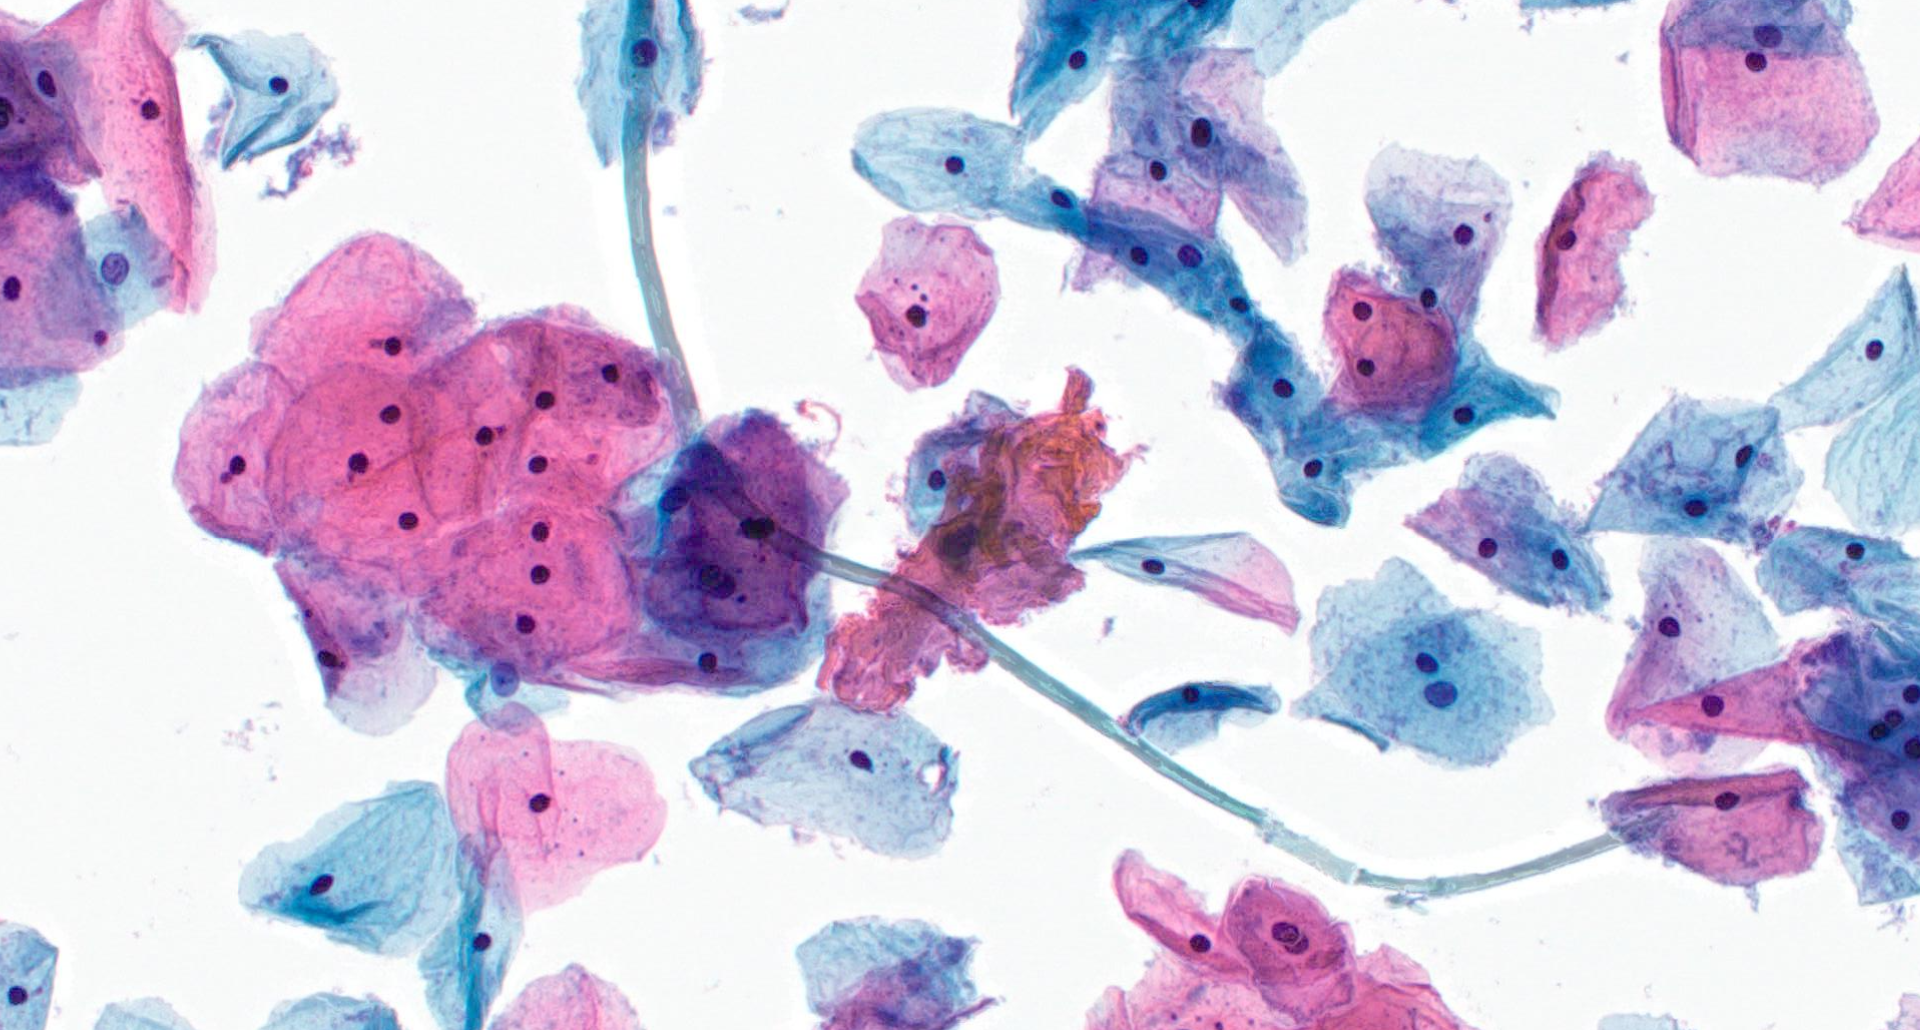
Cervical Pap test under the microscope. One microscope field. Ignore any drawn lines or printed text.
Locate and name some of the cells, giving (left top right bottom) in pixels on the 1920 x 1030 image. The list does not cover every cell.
- (174 9 386 183): superficial squamous cell(s)
- (424 702 699 945): superficial squamous cell(s)
- (677 666 1000 880): superficial squamous cell(s)
- (844 201 1011 418): superficial squamous cell(s)
- (1512 136 1674 381): superficial squamous cell(s)
- (1569 760 1863 926): superficial squamous cell(s)